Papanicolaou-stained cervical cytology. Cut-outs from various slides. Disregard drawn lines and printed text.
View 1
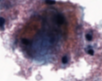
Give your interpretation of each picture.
This shows shift in flora suggestive of bacterial vaginosis.
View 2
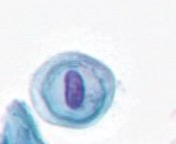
Squamous metaplasia.
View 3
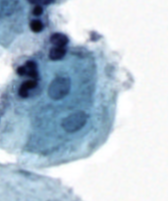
Interpretation: intermediate squamous cell(s).
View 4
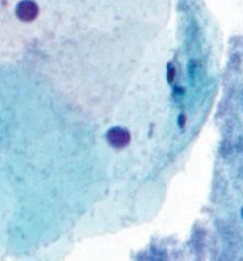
Superficial squamous cell(s). Category: normal cellular component.
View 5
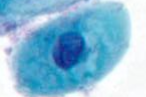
Seen here: squamous metaplasia (category: non-neoplastic finding).